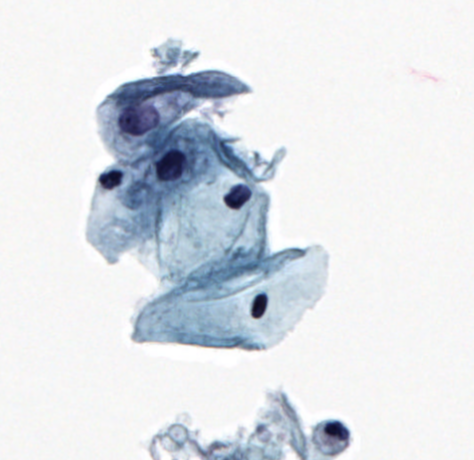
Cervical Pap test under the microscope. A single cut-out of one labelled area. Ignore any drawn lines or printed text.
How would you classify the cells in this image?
Intermediate squamous cell(s). Category: normal cellular component.